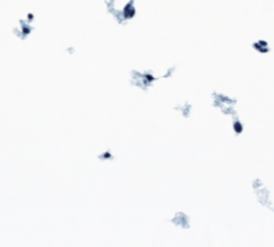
Cervical cytology, Papanicolaou stain.
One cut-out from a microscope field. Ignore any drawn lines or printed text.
Neutrophil(s).